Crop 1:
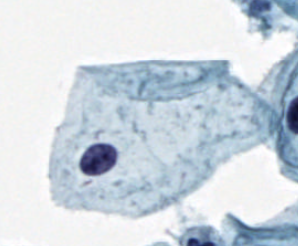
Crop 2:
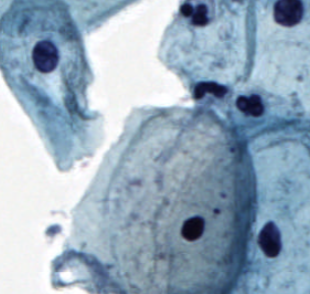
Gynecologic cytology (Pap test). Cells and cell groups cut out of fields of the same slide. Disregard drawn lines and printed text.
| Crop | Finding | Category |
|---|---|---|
| 1 | intermediate squamous cell(s) | normal cellular component |
| 2 | intermediate squamous cell(s) | normal cellular component |